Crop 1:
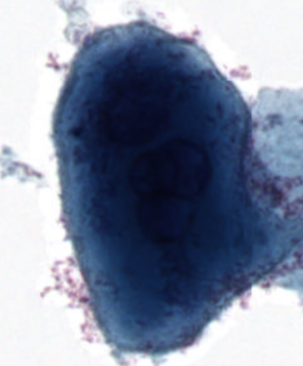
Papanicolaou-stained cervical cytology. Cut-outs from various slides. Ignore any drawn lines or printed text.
Finding: HSV-infected cell(s)
Category: organism
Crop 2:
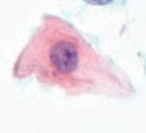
Finding: intermediate squamous cell(s)
Category: normal cellular component
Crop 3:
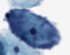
Finding: shift in flora suggestive of bacterial vaginosis
Category: organism